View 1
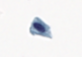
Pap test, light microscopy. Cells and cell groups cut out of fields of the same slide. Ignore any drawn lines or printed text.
{"finding": "LSIL", "category": "epithelial cell abnormality, squamous"}
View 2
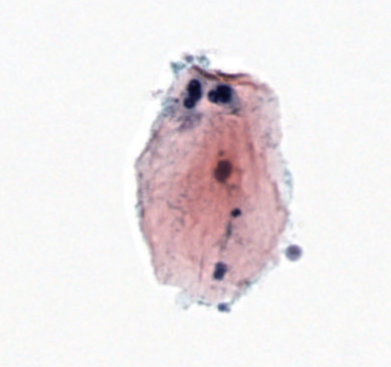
{"finding": "superficial squamous cell(s)", "category": "normal cellular component"}
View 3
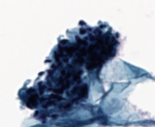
{"finding": "endocervical cell(s)", "category": "normal cellular component"}
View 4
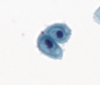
{"finding": "LSIL", "category": "epithelial cell abnormality, squamous"}
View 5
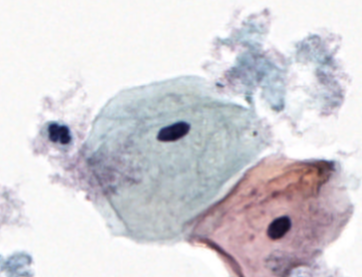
{"finding": "intermediate squamous cell(s)", "category": "normal cellular component"}